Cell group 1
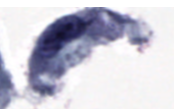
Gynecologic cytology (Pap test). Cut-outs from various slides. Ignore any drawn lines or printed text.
{"finding": "endocervical cell(s)", "category": "normal cellular component"}
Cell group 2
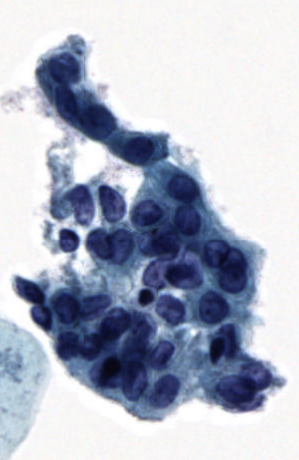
{"finding": "HSIL", "category": "epithelial cell abnormality, squamous"}
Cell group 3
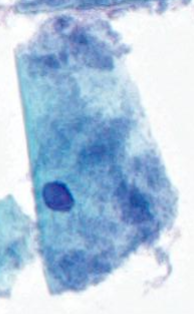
{"finding": "Gardnerella vaginalis", "category": "organism"}